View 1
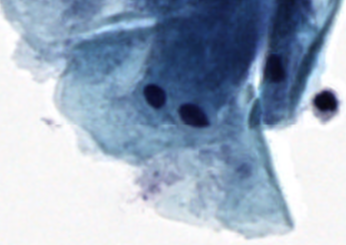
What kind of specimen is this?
Papanicolaou-stained cervical cytology.
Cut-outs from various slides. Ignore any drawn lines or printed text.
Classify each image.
Interpretation: superficial squamous cell(s).
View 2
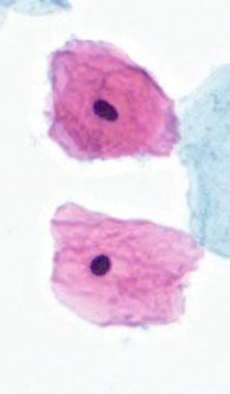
The finding here is superficial squamous cell(s).
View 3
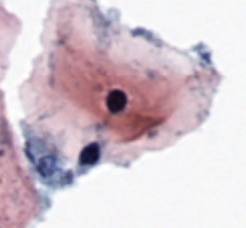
This shows superficial squamous cell(s).
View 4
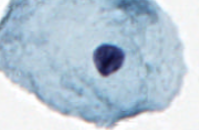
Interpretation: intermediate squamous cell(s).
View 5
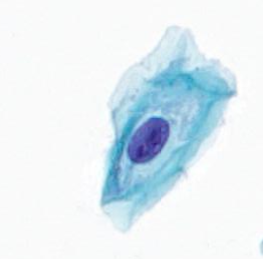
Interpretation: atypical squamous cells of undetermined significance (ASC-US).